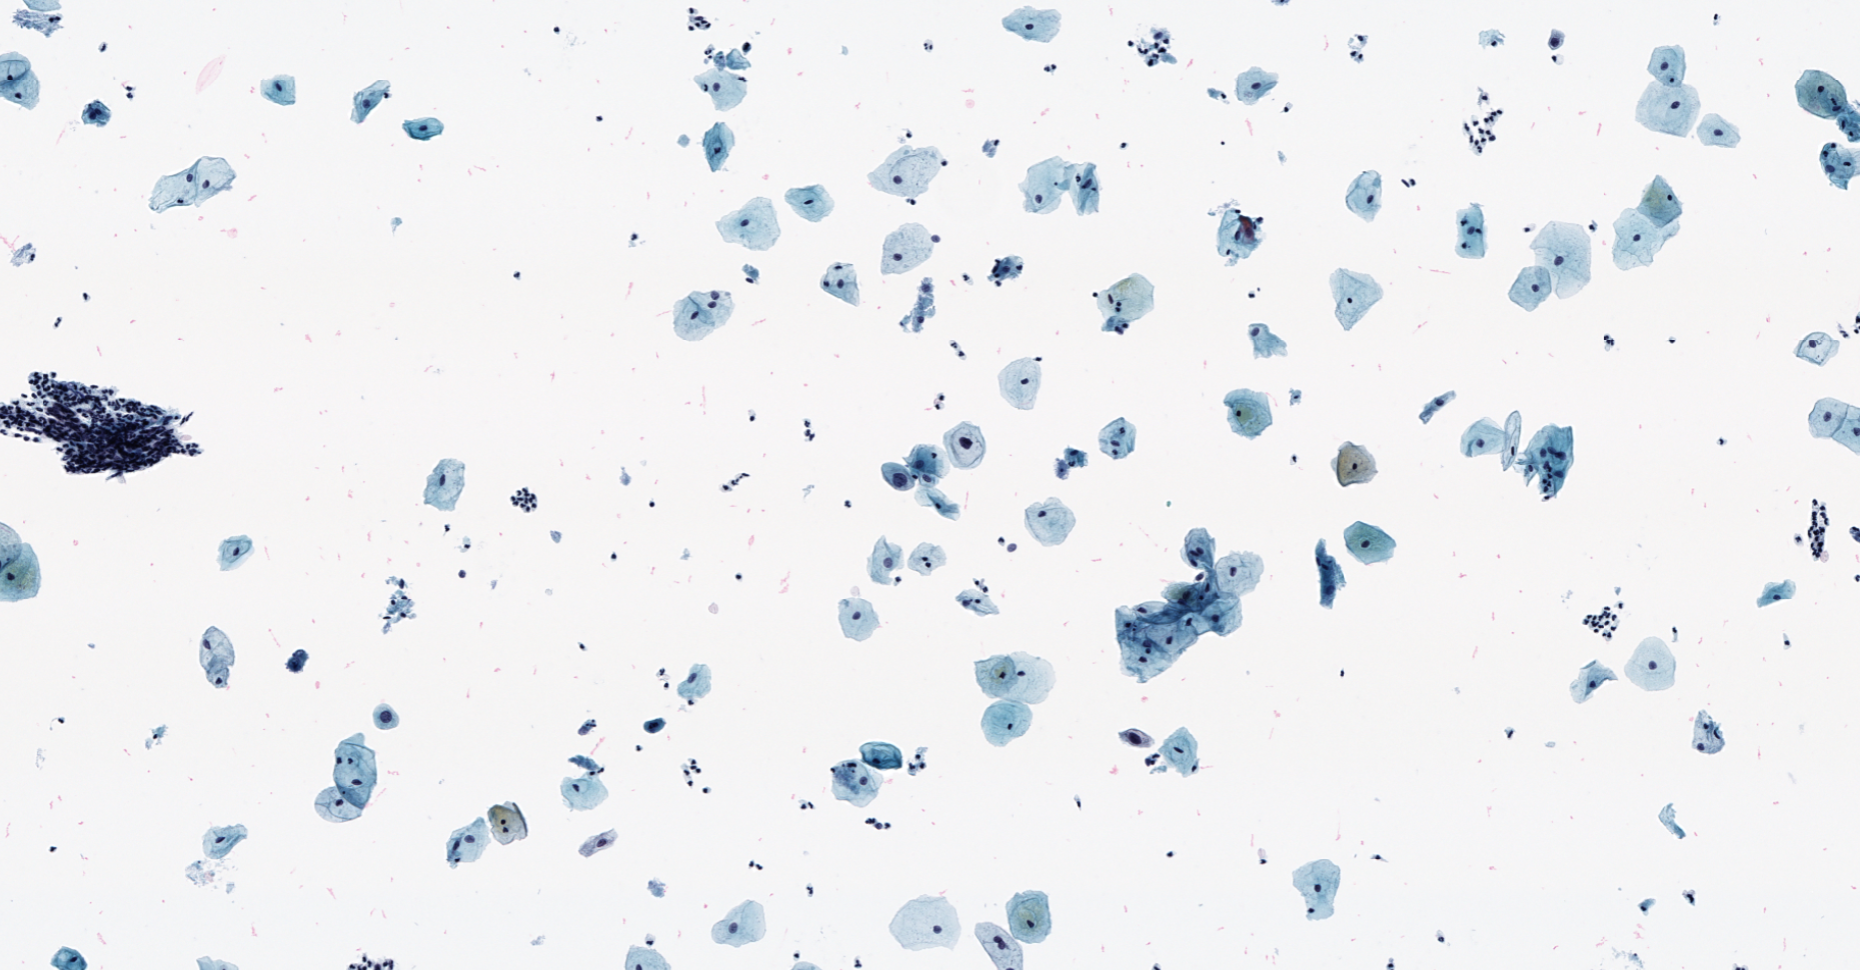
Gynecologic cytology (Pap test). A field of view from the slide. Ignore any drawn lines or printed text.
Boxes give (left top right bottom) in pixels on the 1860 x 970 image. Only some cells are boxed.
Squamous metaplasia at (355 699 423 740)
Atypical squamous cells, cannot exclude HSIL (ASC-H) at (848 436 918 523)
ASC-US at (924 405 1025 480)